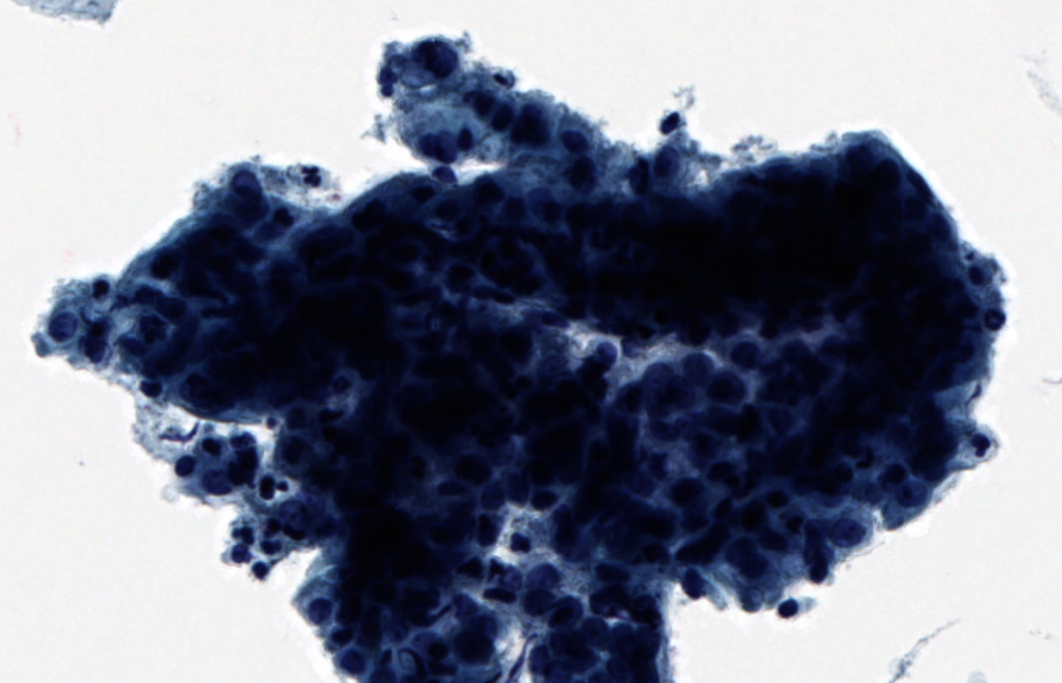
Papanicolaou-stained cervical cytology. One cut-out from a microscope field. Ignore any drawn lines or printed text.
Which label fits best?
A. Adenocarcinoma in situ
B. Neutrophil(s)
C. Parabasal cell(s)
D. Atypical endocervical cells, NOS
C. Parabasal cell(s)